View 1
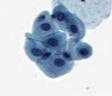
Cervical Pap test under the microscope.
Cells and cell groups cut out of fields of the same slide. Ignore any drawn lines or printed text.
Finding: squamous metaplasia
Category: non-neoplastic finding
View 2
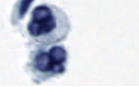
Finding: neutrophil(s)